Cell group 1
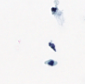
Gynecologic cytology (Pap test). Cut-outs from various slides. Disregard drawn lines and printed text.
Interpretation: polymorphonuclear neutrophil(s).
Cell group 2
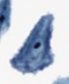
Interpretation: Gardnerella vaginalis.
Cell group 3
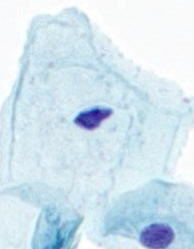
Read as superficial squamous cell(s).